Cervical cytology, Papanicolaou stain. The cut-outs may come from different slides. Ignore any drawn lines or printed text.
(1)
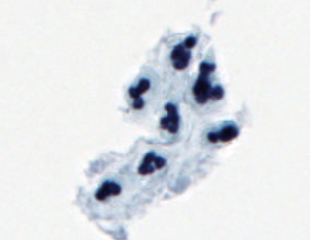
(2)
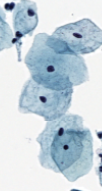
Image 1: polymorphonuclear neutrophil(s)
Image 2: intermediate squamous cell(s)